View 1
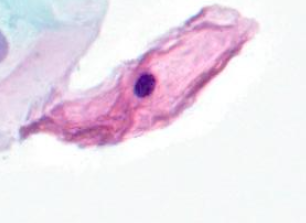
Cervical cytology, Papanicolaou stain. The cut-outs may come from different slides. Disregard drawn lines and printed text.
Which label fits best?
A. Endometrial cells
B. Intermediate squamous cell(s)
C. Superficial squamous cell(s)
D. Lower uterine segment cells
C. Superficial squamous cell(s)
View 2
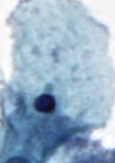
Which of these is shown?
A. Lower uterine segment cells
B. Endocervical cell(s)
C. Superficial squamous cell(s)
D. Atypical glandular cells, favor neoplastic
C. Superficial squamous cell(s)